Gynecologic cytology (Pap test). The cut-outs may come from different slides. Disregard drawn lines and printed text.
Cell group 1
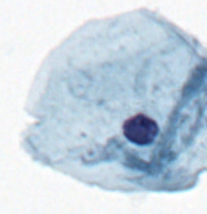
Intermediate squamous cell(s). Category: normal cellular component.
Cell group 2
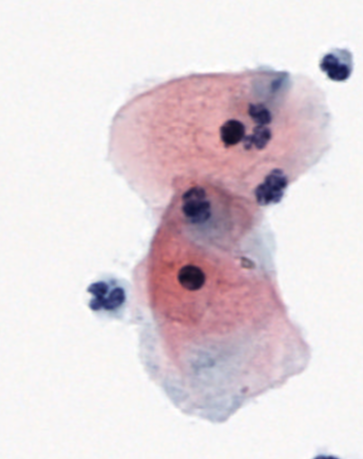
The finding here is superficial squamous cell(s).
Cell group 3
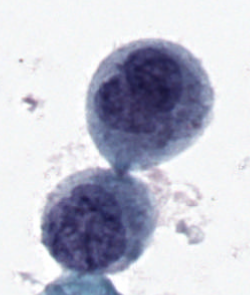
Read as atypical squamous cells, cannot exclude HSIL (ASC-H).
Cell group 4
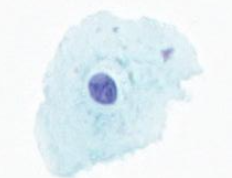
This shows squamous cell(s) with a perinuclear halo.